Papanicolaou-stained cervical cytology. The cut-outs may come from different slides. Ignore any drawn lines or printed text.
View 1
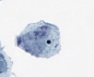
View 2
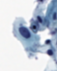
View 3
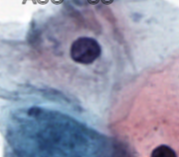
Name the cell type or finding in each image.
View 1: shift in flora suggestive of bacterial vaginosis
View 2: atypical squamous cells, cannot exclude HSIL (ASC-H)
View 3: intermediate squamous cell(s)